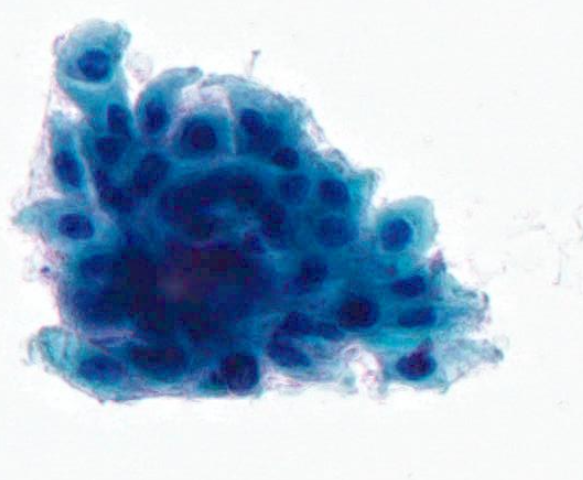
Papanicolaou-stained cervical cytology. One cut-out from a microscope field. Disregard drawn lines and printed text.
Read as squamous metaplasia.